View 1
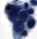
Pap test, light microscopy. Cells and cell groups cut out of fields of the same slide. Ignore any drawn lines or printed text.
This shows ASC-H.
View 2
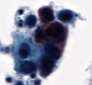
Interpretation: high-grade squamous intraepithelial lesion (HSIL).
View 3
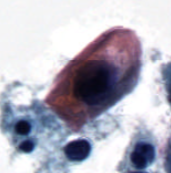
The finding here is keratotic change.
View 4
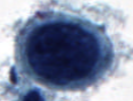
ASC-H.
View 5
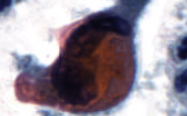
Seen here: squamous cell carcinoma (category: epithelial cell abnormality, squamous).
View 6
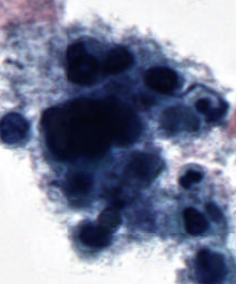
ASC-H.